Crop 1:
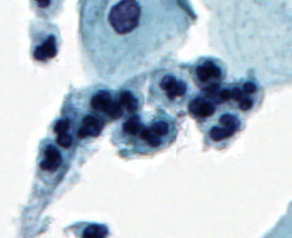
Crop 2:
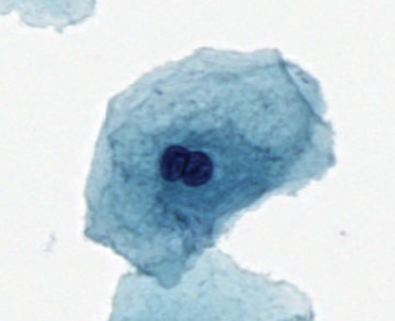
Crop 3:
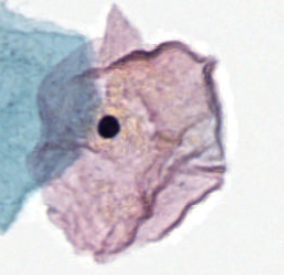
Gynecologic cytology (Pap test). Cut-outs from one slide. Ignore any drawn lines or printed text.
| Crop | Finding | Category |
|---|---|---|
| 1 | polymorphonuclear neutrophil(s) | - |
| 2 | intermediate squamous cell(s) | normal cellular component |
| 3 | superficial squamous cell(s) | normal cellular component |